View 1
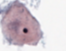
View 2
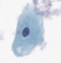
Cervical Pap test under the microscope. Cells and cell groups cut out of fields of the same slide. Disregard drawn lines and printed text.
View 1: superficial squamous cell(s)
View 2: intermediate squamous cell(s)